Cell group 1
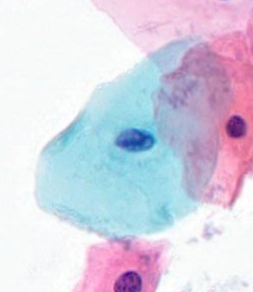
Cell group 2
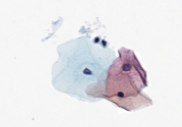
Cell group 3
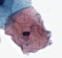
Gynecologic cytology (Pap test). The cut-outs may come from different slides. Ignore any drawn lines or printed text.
Cell group 1: superficial squamous cell(s)
Cell group 2: superficial squamous cell(s)
Cell group 3: superficial squamous cell(s)